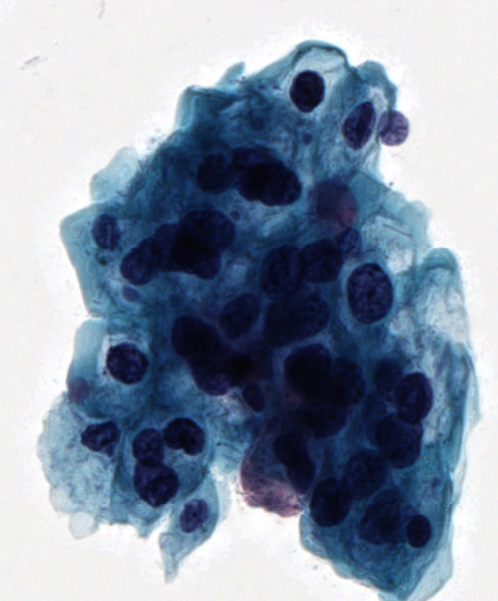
Gynecologic cytology (Pap test).
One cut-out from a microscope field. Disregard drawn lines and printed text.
Interpretation: LSIL.